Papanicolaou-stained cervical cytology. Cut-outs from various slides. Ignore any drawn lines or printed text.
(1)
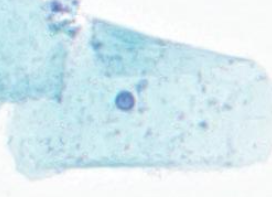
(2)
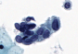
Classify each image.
Image 1: superficial squamous cell(s)
Image 2: HSIL